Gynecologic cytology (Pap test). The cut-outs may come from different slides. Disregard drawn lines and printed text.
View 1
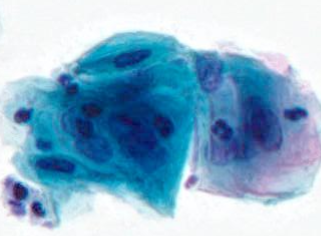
Read as squamous metaplasia.
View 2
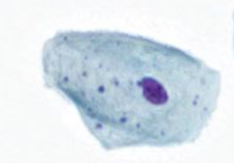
Intermediate squamous cell(s). Category: normal cellular component.
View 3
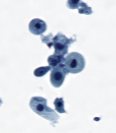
The finding here is parabasal cell(s).
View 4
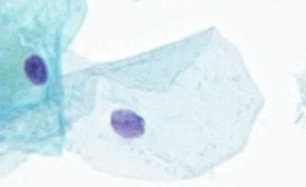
Interpretation: intermediate squamous cell(s).
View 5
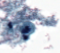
Seen here: squamous metaplasia (category: non-neoplastic finding).
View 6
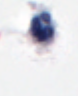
Polymorphonuclear neutrophil(s).